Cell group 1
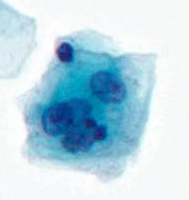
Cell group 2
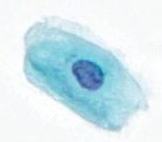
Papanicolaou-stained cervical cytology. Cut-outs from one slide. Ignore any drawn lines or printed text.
Cell group 1: squamous metaplasia
Cell group 2: intermediate squamous cell(s)